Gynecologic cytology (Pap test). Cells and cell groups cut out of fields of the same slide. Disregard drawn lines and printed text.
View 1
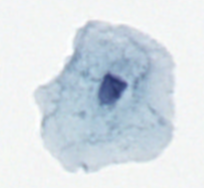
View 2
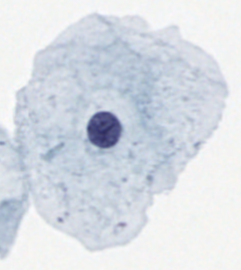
View 1: intermediate squamous cell(s)
View 2: intermediate squamous cell(s)